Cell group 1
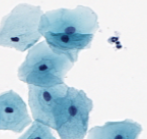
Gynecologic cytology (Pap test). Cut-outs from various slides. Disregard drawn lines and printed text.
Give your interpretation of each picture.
Intermediate squamous cell(s).
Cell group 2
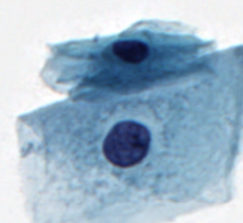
The finding here is intermediate squamous cell(s).
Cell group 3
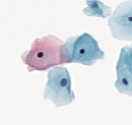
Read as superficial squamous cell(s).
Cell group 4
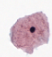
Superficial squamous cell(s).